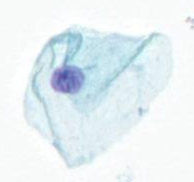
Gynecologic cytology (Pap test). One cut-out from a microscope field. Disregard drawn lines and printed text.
{"finding": "intermediate squamous cell(s)", "category": "normal cellular component"}